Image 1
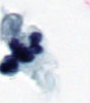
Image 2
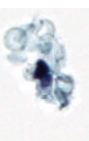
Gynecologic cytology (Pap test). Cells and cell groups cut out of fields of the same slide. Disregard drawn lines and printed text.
Image 1: neutrophil(s)
Image 2: neutrophil(s)